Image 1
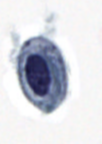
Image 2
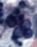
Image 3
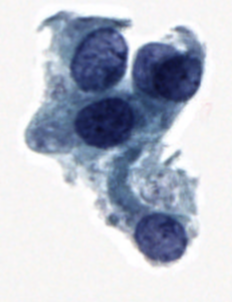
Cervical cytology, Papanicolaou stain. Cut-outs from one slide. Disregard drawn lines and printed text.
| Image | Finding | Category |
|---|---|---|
| 1 | parabasal cell(s) | normal cellular component |
| 2 | HSIL | epithelial cell abnormality, squamous |
| 3 | ASC-H | epithelial cell abnormality, squamous |